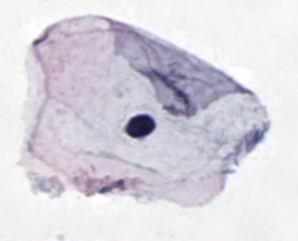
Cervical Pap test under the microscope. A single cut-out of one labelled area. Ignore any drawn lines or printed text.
Read as superficial squamous cell(s).